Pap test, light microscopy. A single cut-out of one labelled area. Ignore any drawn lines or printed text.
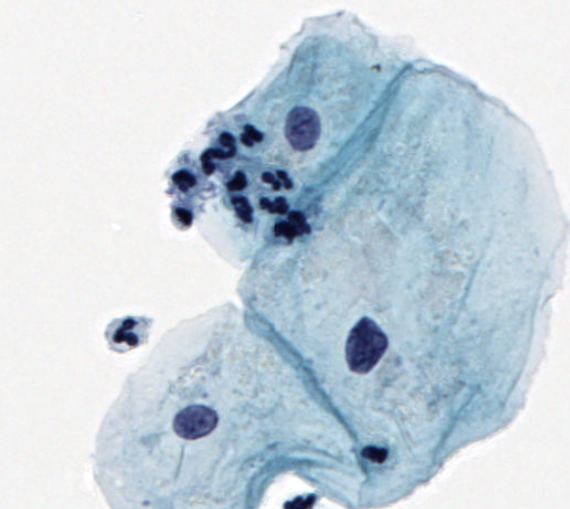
Interpretation: intermediate squamous cell(s).